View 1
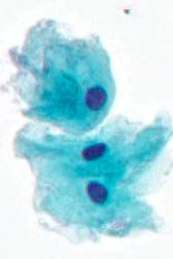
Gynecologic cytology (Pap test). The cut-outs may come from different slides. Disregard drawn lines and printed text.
Seen here: intermediate squamous cell(s) (category: normal cellular component).
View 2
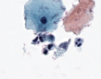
The finding here is Trichomonas vaginalis.
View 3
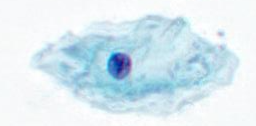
This shows intermediate squamous cell(s).